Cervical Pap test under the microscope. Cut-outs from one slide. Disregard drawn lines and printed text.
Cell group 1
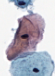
Finding: superficial squamous cell(s)
Category: normal cellular component
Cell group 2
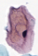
Finding: superficial squamous cell(s)
Category: normal cellular component
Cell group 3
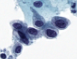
Finding: high-grade squamous intraepithelial lesion (HSIL)
Category: epithelial cell abnormality, squamous
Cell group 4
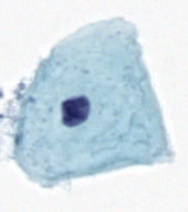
Finding: intermediate squamous cell(s)
Category: normal cellular component
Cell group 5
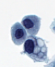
Finding: high-grade squamous intraepithelial lesion (HSIL)
Category: epithelial cell abnormality, squamous